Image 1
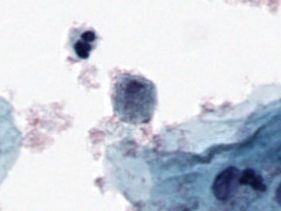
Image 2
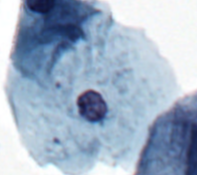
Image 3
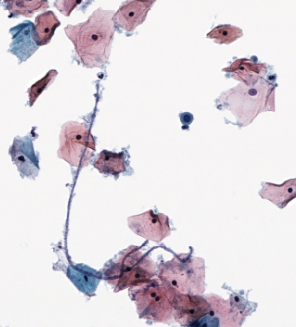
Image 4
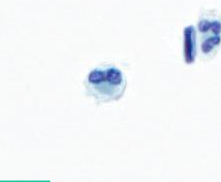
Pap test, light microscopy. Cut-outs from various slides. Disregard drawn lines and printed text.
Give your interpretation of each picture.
Image 1: Trichomonas vaginalis
Image 2: intermediate squamous cell(s)
Image 3: Candida spp.
Image 4: polymorphonuclear neutrophil(s)